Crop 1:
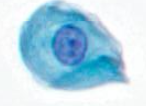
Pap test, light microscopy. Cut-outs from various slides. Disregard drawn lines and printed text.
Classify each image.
Squamous metaplasia. Category: non-neoplastic finding.
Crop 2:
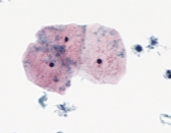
Superficial squamous cell(s).